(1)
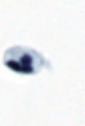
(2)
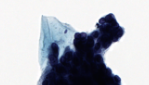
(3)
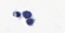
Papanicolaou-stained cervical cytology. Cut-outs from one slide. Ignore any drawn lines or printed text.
Image 1: polymorphonuclear neutrophil(s)
Image 2: ASC-H
Image 3: high-grade squamous intraepithelial lesion (HSIL)